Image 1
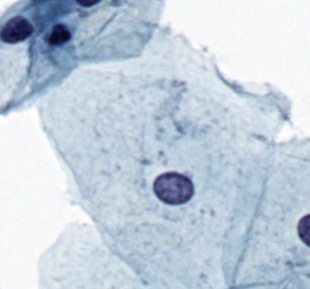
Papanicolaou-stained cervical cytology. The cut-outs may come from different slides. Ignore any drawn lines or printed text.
Read as intermediate squamous cell(s).
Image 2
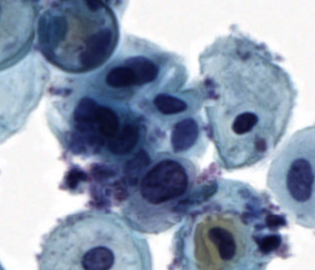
Read as HSIL.
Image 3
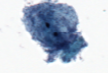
Read as Gardnerella vaginalis (shift in flora suggestive of bacterial vaginosis).
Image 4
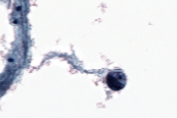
Atypical glandular cells, not otherwise specified (AGC-NOS).
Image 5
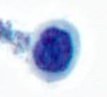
HSIL.